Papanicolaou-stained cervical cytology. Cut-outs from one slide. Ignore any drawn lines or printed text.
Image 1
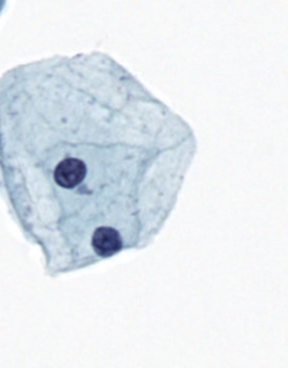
Interpretation: intermediate squamous cell(s).
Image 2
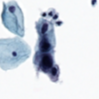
Low-grade squamous intraepithelial lesion (LSIL).
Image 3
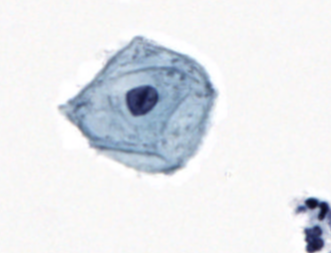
Intermediate squamous cell(s). Category: normal cellular component.
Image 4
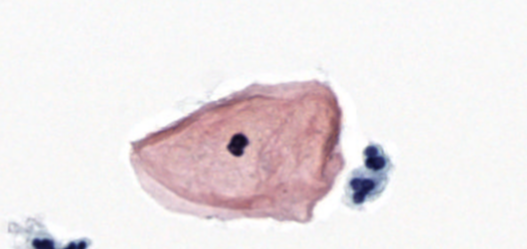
Seen here: superficial squamous cell(s) (category: normal cellular component).
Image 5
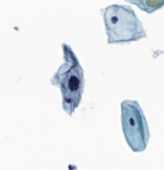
Low-grade squamous intraepithelial lesion (LSIL).